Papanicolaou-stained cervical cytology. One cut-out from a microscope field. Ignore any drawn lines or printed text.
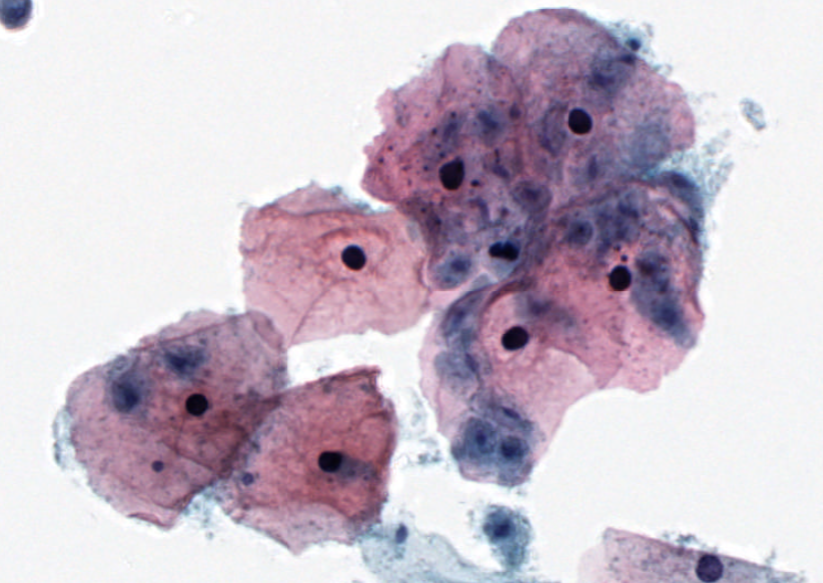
Finding: Gardnerella vaginalis
Category: organism